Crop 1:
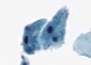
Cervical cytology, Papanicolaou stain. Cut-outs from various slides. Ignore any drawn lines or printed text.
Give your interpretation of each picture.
Read as shift in flora suggestive of bacterial vaginosis.
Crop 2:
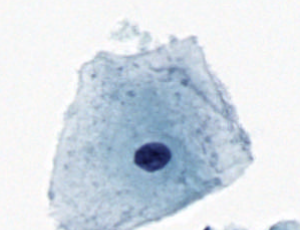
The finding here is intermediate squamous cell(s).
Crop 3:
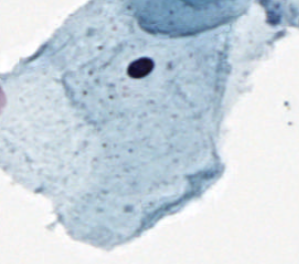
The finding here is superficial squamous cell(s).